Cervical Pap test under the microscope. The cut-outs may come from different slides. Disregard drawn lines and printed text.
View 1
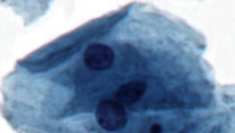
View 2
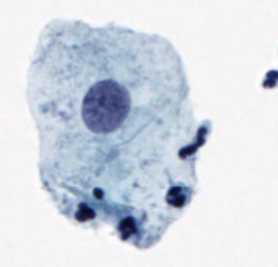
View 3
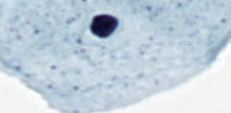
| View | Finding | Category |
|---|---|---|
| 1 | intermediate squamous cell(s) | normal cellular component |
| 2 | intermediate squamous cell(s) | normal cellular component |
| 3 | superficial squamous cell(s) | normal cellular component |